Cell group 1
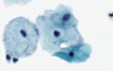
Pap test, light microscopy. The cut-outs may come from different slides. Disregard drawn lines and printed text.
Interpretation: superficial squamous cell(s).
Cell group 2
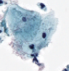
Superficial squamous cell(s). Category: normal cellular component.
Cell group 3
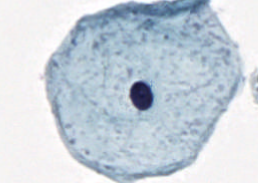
Read as intermediate squamous cell(s).
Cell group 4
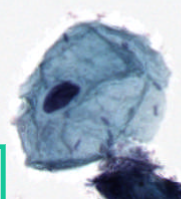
Seen here: intermediate squamous cell(s) (category: normal cellular component).
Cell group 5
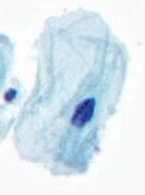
Intermediate squamous cell(s).
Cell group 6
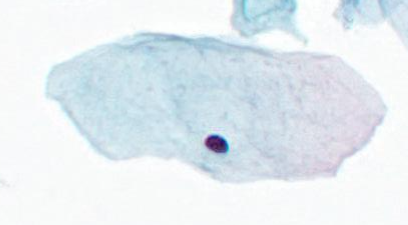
Superficial squamous cell(s). Category: normal cellular component.